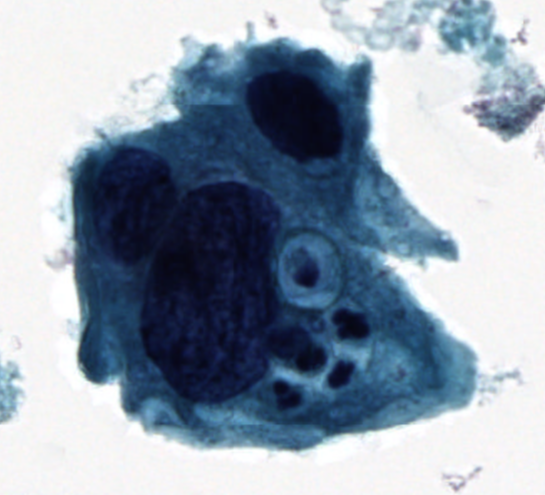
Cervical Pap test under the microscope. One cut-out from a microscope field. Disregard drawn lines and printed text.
Read as high-grade squamous intraepithelial lesion (HSIL).